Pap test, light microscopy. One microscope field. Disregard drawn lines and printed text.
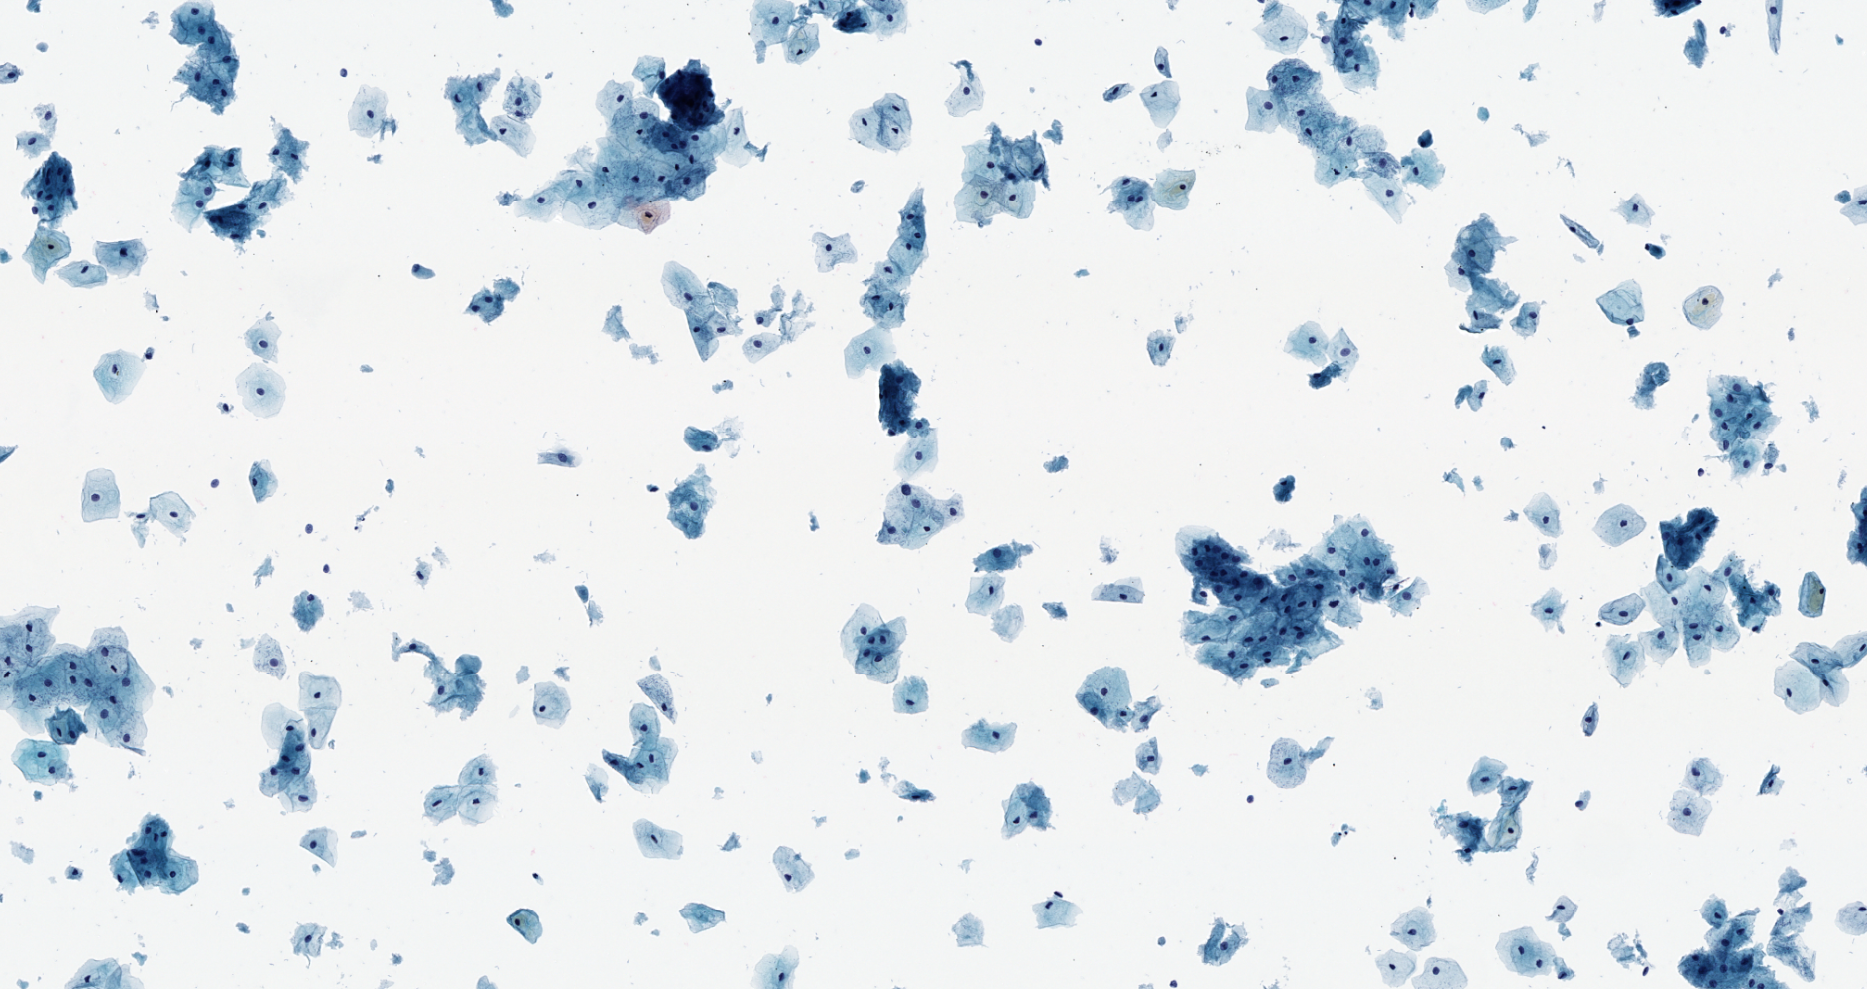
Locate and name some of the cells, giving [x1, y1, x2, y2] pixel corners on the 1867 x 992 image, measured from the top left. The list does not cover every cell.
Superficial squamous cell(s) at [522, 668, 583, 738]
Intermediate squamous cell(s) at [854, 460, 985, 562]
Superficial squamous cell(s) at [1672, 264, 1737, 344]